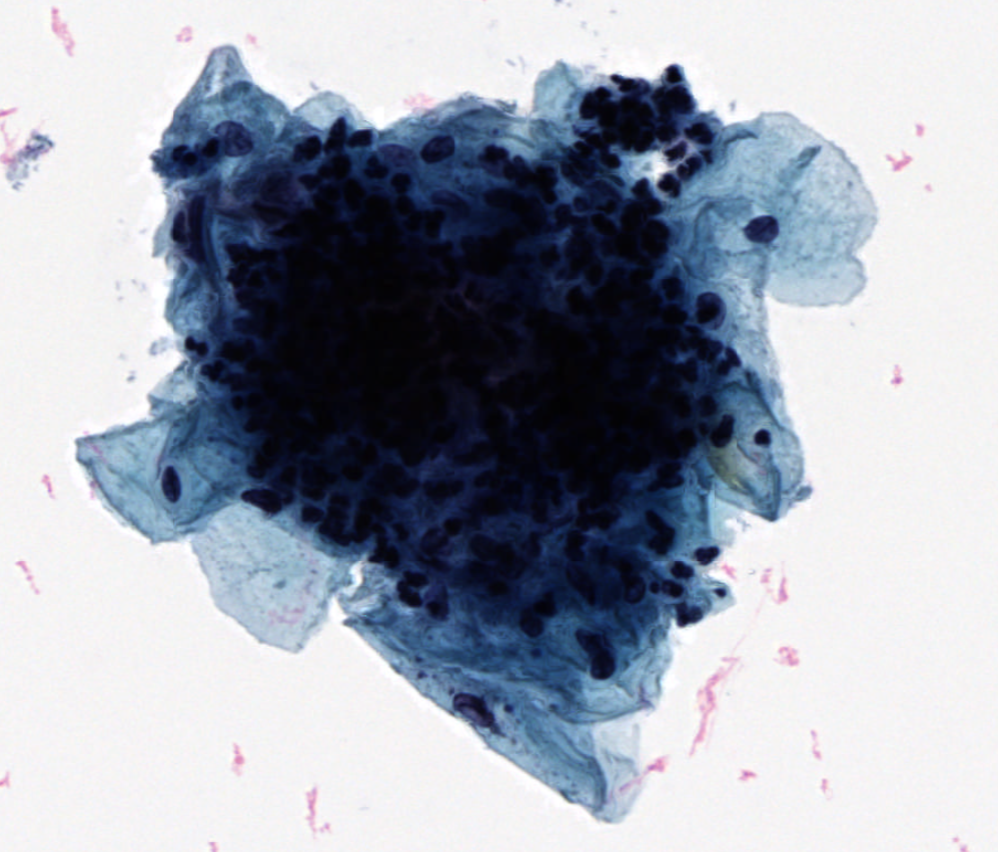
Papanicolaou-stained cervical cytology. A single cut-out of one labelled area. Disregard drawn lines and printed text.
The finding here is ASC-H.